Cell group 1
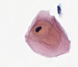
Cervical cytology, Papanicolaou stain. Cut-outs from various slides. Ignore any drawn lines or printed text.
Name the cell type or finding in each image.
This shows superficial squamous cell(s).
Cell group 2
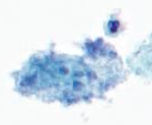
Interpretation: shift in flora suggestive of bacterial vaginosis.
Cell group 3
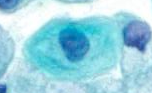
Read as squamous metaplasia.
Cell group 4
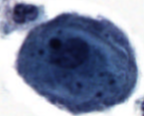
The finding here is intermediate squamous cell(s).
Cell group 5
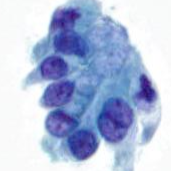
Endocervical cell(s). Category: normal cellular component.
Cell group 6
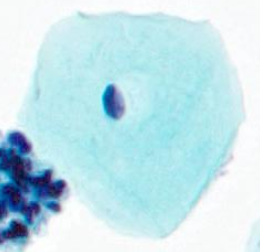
Interpretation: superficial squamous cell(s).